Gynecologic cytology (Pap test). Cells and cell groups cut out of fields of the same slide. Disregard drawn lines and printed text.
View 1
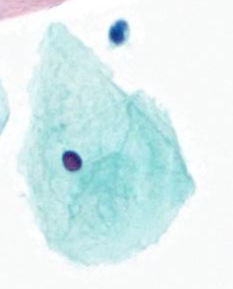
Finding: superficial squamous cell(s)
Category: normal cellular component
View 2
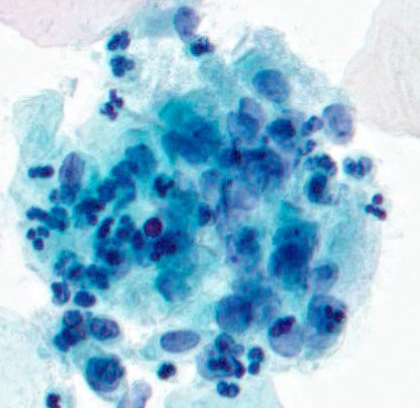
Finding: endocervical glandular cell(s)
Category: normal cellular component
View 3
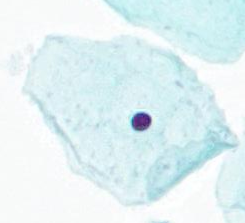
Finding: superficial squamous cell(s)
Category: normal cellular component
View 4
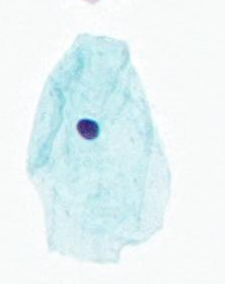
Finding: superficial squamous cell(s)
Category: normal cellular component
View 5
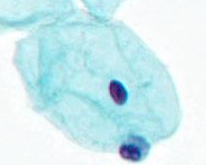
Finding: superficial squamous cell(s)
Category: normal cellular component